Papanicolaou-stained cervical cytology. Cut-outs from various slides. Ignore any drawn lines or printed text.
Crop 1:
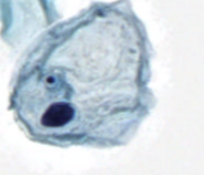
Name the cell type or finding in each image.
The finding here is superficial squamous cell(s).
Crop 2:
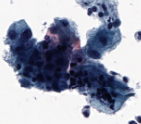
The finding here is ASC-US.
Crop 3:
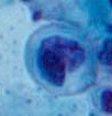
Interpretation: ASC-H.
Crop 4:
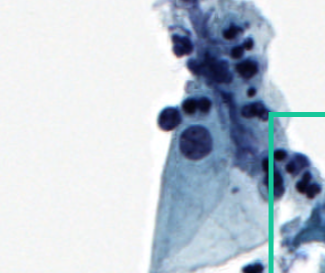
Read as intermediate squamous cell(s).
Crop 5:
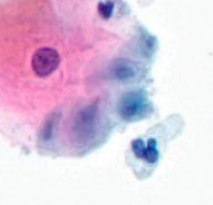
Read as Trichomonas vaginalis.
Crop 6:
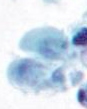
The finding here is Trichomonas vaginalis.
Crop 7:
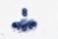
Interpretation: polymorphonuclear neutrophil(s).
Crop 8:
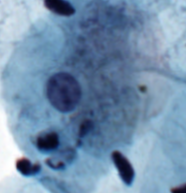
Intermediate squamous cell(s).